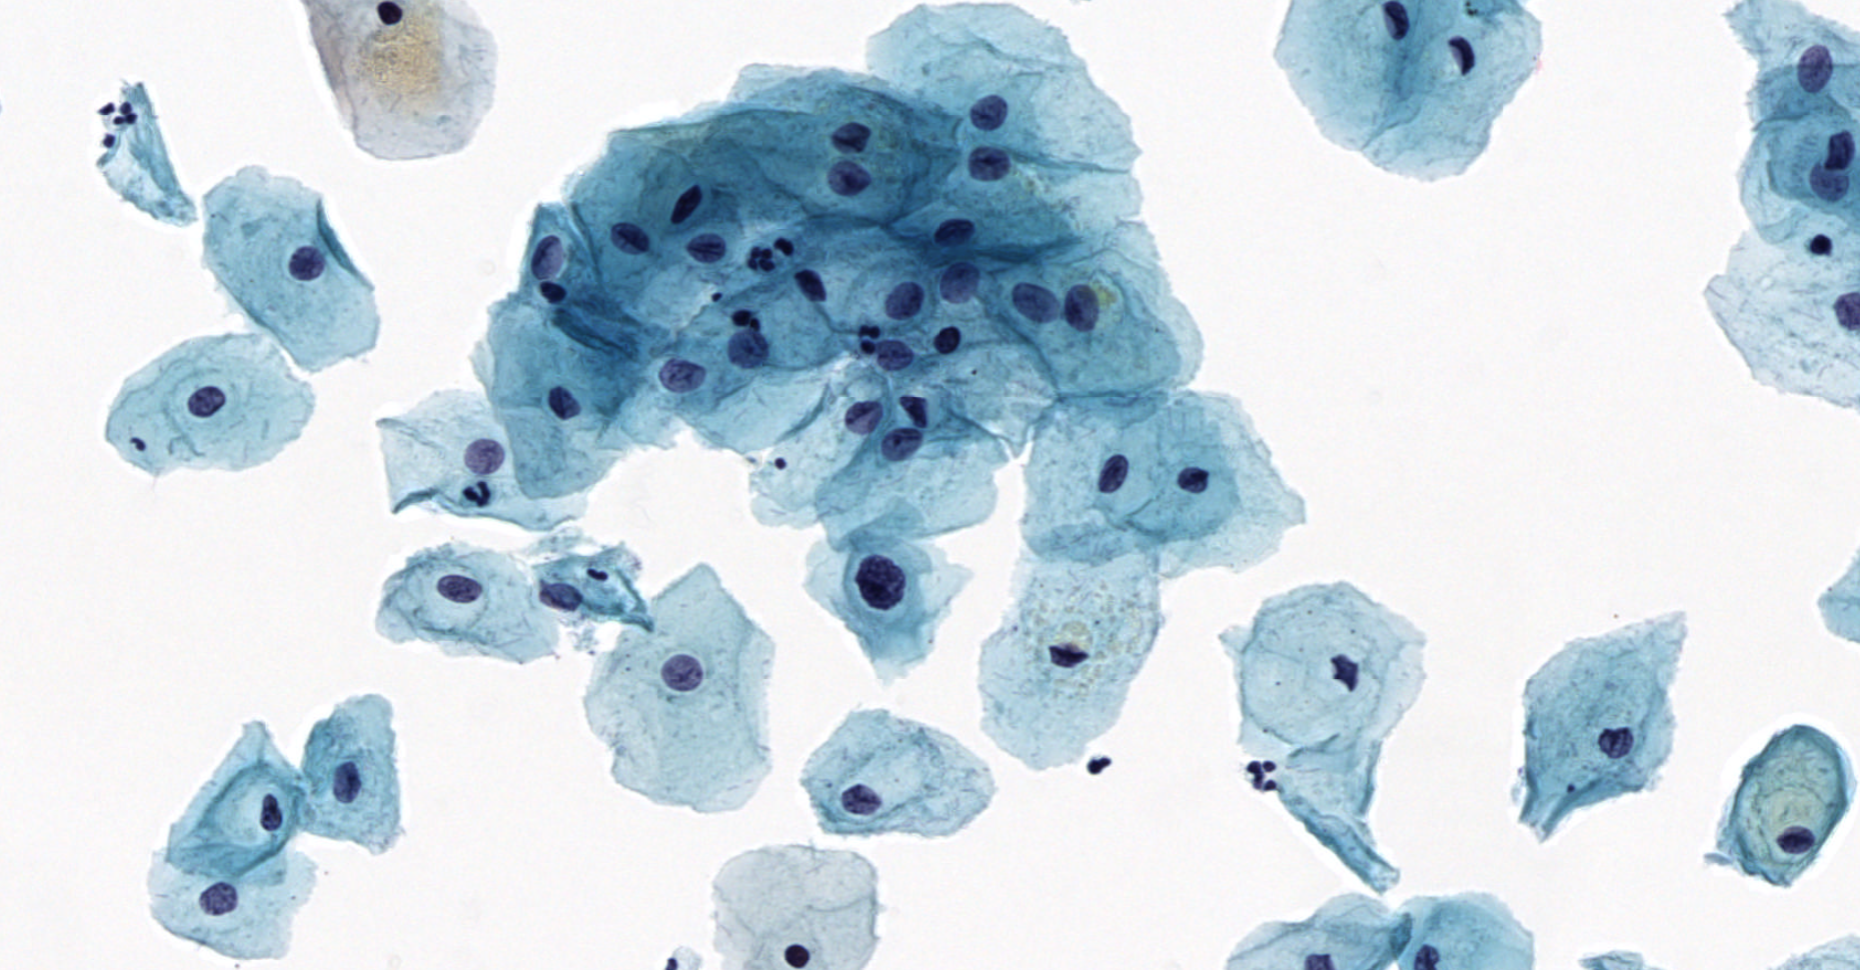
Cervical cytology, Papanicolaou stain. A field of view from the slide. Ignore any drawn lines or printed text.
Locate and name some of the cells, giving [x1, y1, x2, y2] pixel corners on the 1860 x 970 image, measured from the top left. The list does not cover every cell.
Intermediate squamous cell(s) at [15, 692, 503, 963]
Intermediate squamous cell(s) at [96, 322, 343, 510]
Intermediate squamous cell(s) at [179, 139, 424, 372]
Intermediate squamous cell(s) at [374, 532, 583, 661]
Intermediate squamous cell(s) at [566, 569, 780, 834]
Intermediate squamous cell(s) at [697, 58, 1060, 302]
LSIL at [765, 521, 1003, 711]
Intermediate squamous cell(s) at [1023, 379, 1329, 624]
Intermediate squamous cell(s) at [1202, 0, 1565, 215]
Intermediate squamous cell(s) at [1486, 593, 1707, 851]
Intermediate squamous cell(s) at [1702, 711, 1860, 943]